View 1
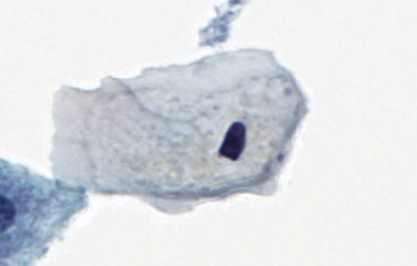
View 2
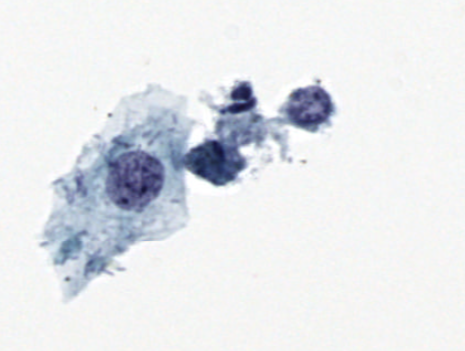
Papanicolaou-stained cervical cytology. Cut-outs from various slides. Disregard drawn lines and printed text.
{"view_1": "superficial squamous cell(s)", "view_2": "intermediate squamous cell(s)"}